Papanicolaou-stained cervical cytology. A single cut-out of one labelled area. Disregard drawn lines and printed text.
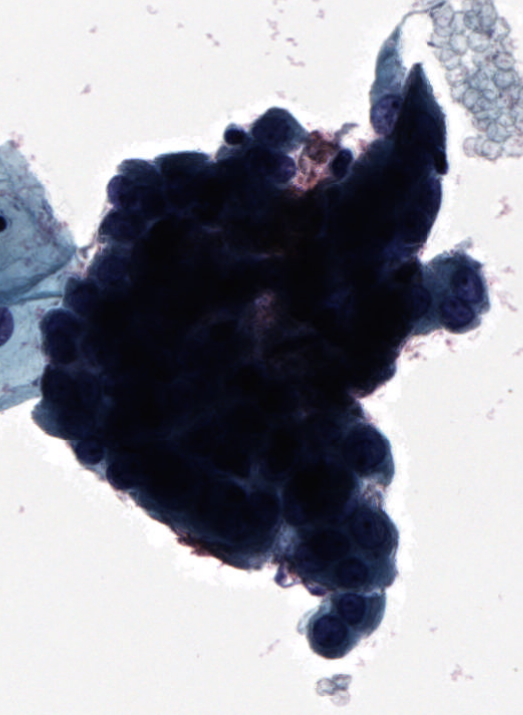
Interpretation: endometrial cells.